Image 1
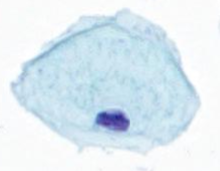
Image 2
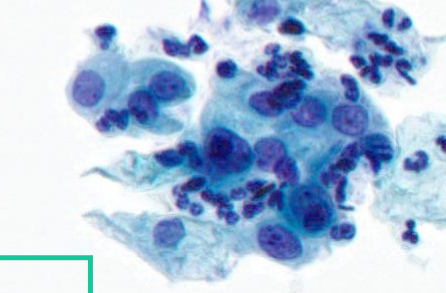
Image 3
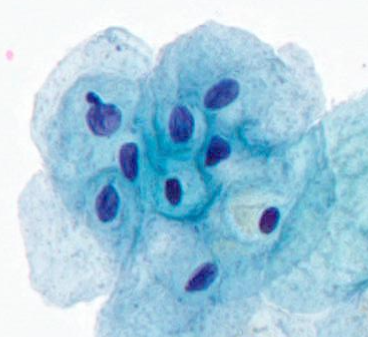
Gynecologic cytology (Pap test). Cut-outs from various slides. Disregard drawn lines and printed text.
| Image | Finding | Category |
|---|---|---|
| 1 | intermediate squamous cell(s) | normal cellular component |
| 2 | ASC-H | epithelial cell abnormality, squamous |
| 3 | ASC-US | epithelial cell abnormality, squamous |